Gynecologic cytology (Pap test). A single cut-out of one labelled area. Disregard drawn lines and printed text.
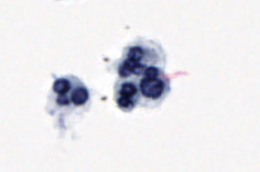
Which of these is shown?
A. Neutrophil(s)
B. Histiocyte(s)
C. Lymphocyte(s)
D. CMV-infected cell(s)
A. Neutrophil(s)